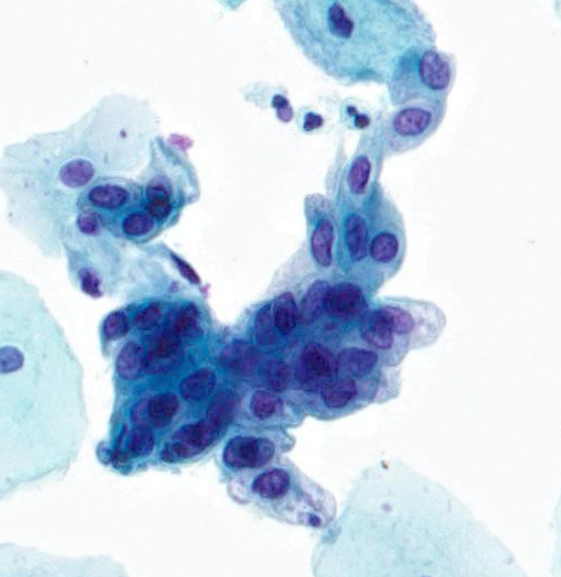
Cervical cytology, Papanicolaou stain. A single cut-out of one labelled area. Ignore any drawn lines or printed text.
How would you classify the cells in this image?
Squamous metaplasia. Category: non-neoplastic finding.